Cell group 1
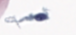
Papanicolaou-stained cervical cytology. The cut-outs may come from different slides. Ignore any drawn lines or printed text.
The finding here is endocervical glandular cell(s).
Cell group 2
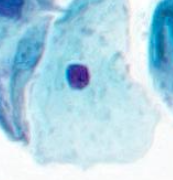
This shows superficial squamous cell(s).
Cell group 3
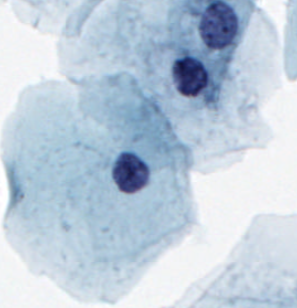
Interpretation: intermediate squamous cell(s).
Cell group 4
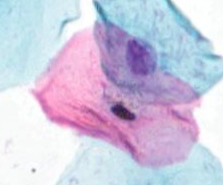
This shows superficial squamous cell(s).
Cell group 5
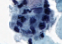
Seen here: endocervical glandular cell(s) (category: normal cellular component).